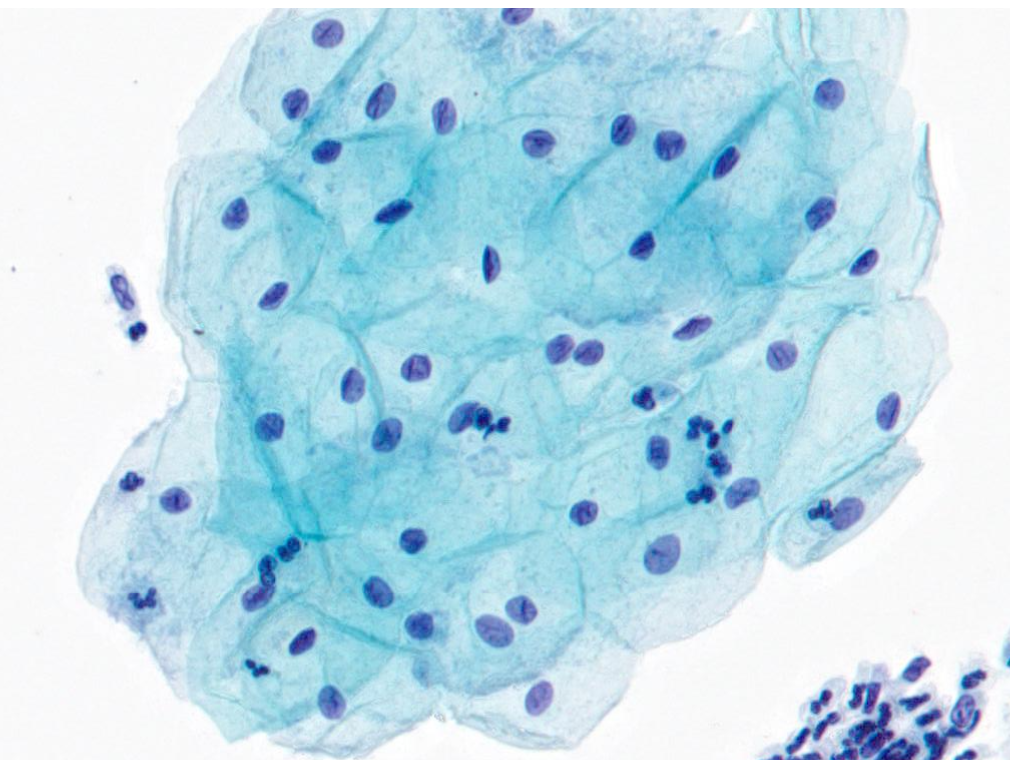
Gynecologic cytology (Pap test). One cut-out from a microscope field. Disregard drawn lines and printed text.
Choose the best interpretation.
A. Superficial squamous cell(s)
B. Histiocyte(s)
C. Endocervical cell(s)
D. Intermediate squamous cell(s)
D. Intermediate squamous cell(s)